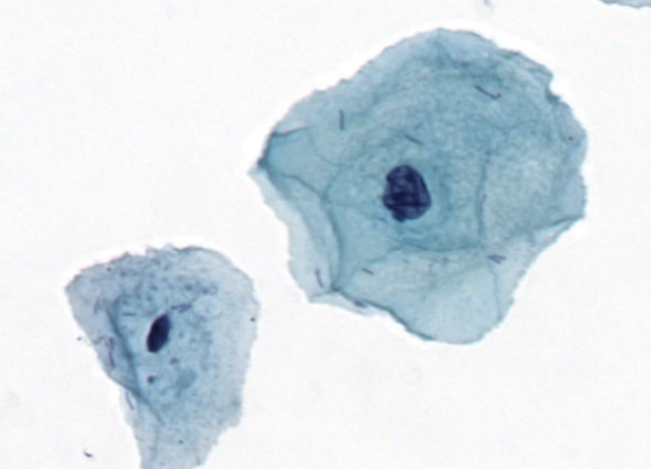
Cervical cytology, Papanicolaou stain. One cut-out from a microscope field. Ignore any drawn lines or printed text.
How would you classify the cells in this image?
Intermediate squamous cell(s). Category: normal cellular component.